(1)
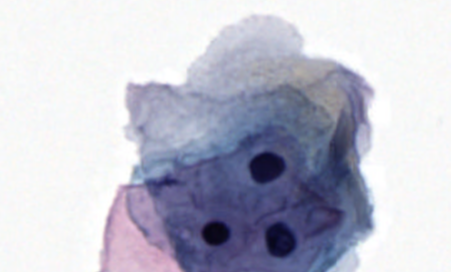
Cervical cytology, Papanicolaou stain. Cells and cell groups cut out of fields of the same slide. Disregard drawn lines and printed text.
Seen here: superficial squamous cell(s) (category: normal cellular component).
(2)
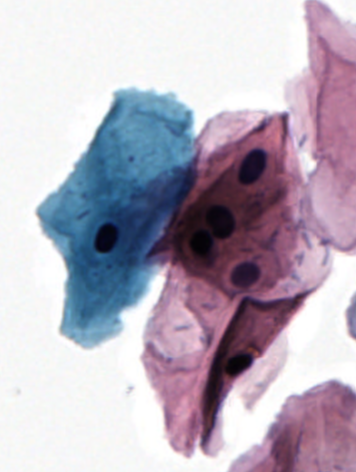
The finding here is superficial squamous cell(s).
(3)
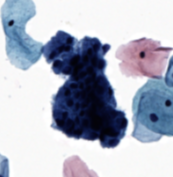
This shows endocervical cell(s).
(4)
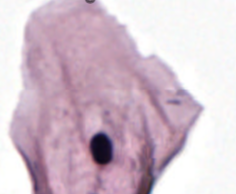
Read as superficial squamous cell(s).
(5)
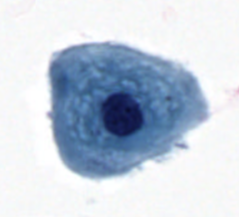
Parabasal cell(s). Category: normal cellular component.